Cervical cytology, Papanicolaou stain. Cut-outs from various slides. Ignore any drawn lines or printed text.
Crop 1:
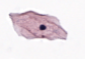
The finding here is superficial squamous cell(s).
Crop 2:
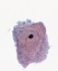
This shows superficial squamous cell(s).
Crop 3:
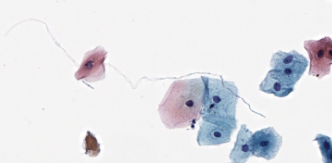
Fungal organisms morphologically consistent with Candida spp. Category: organism.
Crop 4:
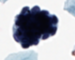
The finding here is endometrial cells.
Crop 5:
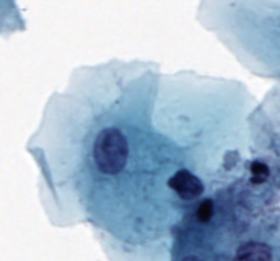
Interpretation: intermediate squamous cell(s).